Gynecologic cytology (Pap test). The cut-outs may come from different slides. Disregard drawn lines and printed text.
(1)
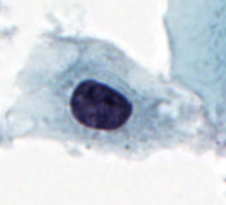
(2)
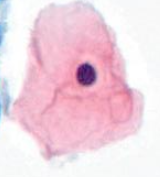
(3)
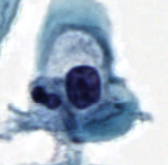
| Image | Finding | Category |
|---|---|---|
| 1 | atypical squamous cells of undetermined significance (ASC-US) | epithelial cell abnormality, squamous |
| 2 | superficial squamous cell(s) | normal cellular component |
| 3 | LSIL | epithelial cell abnormality, squamous |